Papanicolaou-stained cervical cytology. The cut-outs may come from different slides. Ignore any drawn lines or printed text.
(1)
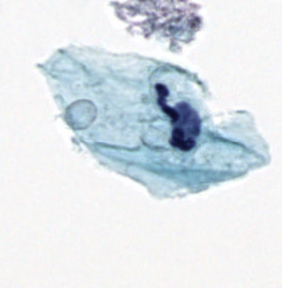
Intermediate squamous cell(s).
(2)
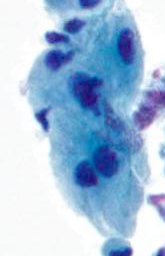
Read as squamous metaplasia.
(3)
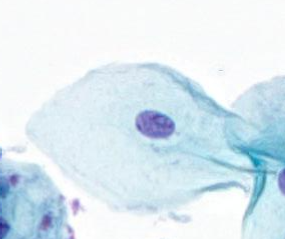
This shows intermediate squamous cell(s).
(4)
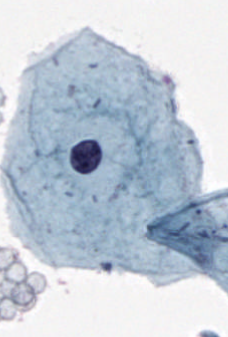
Intermediate squamous cell(s).